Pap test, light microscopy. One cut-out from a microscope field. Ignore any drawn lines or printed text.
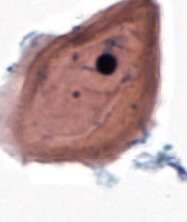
{"finding": "superficial squamous cell(s)", "category": "normal cellular component"}